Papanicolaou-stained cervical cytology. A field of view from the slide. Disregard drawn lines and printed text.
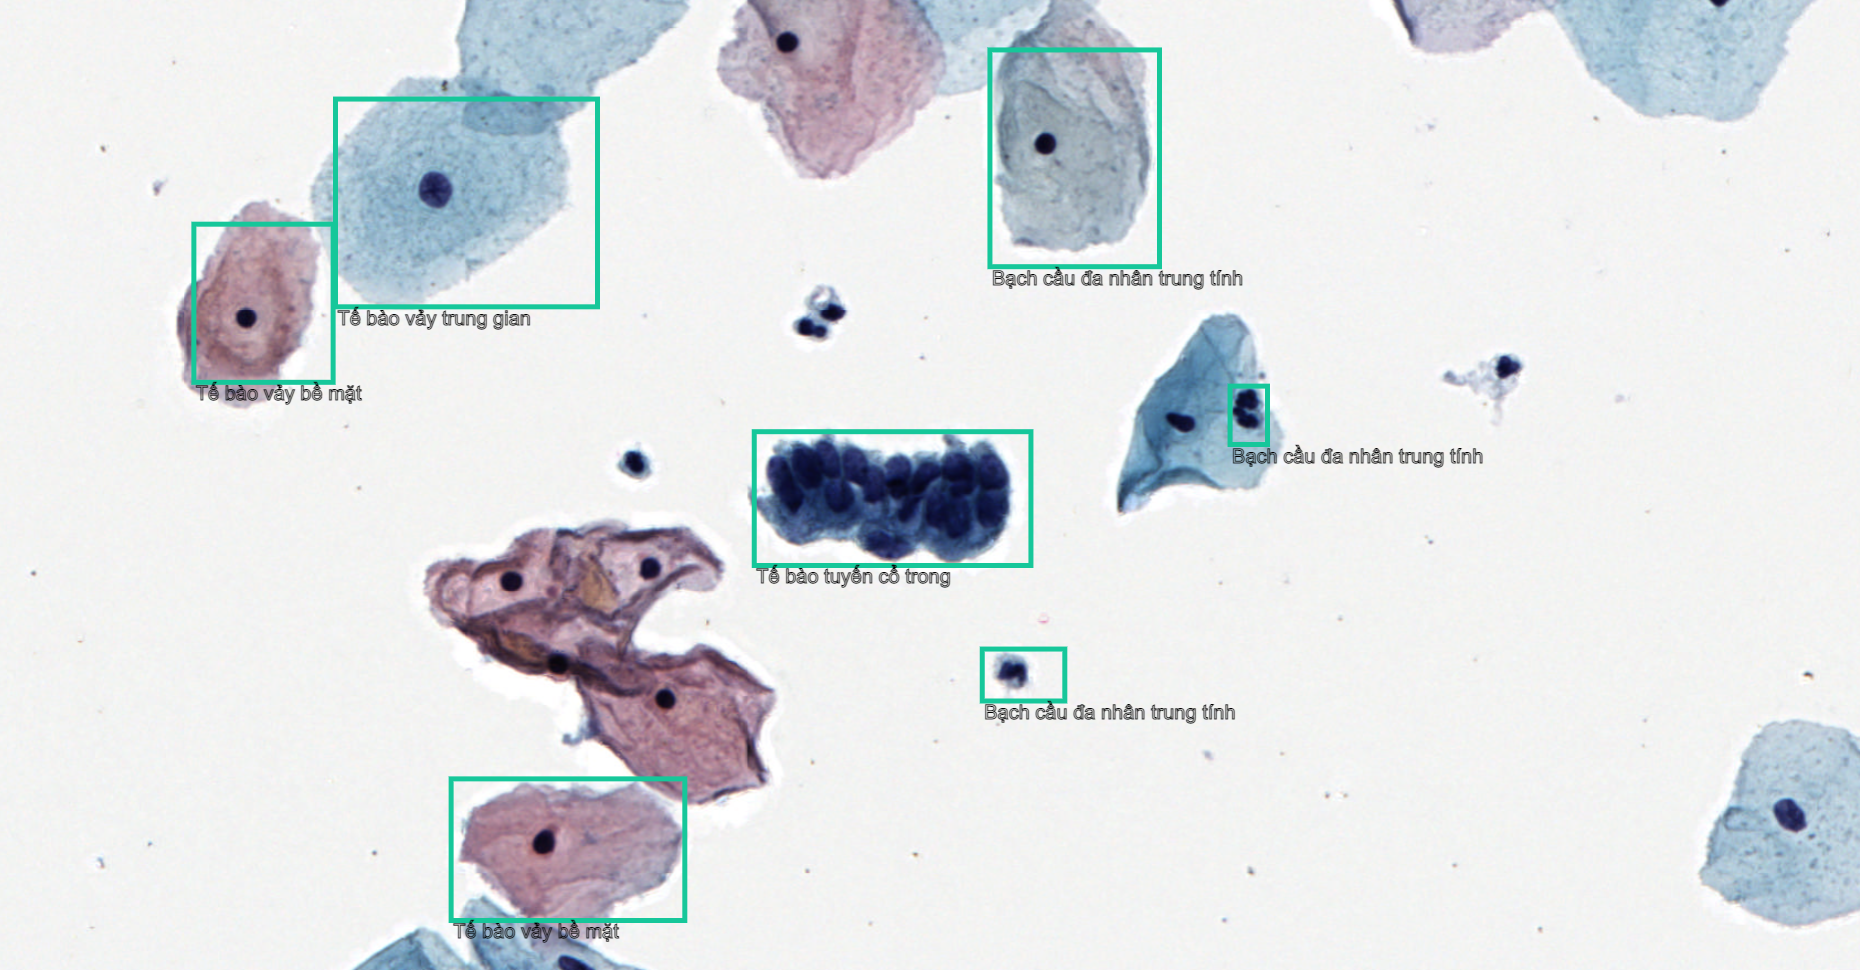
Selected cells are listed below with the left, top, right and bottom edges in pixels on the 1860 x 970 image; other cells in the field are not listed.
1. Superficial squamous cell(s): left=194, top=224, right=333, bottom=382
2. Intermediate squamous cell(s): left=335, top=99, right=597, bottom=307
3. Superficial squamous cell(s): left=451, top=779, right=685, bottom=920
4. Endocervical cell(s): left=754, top=432, right=1031, bottom=565
5. Neutrophil(s): left=982, top=649, right=1065, bottom=701
6. Neutrophil(s): left=990, top=50, right=1159, bottom=267
7. Neutrophil(s): left=1230, top=386, right=1268, bottom=445